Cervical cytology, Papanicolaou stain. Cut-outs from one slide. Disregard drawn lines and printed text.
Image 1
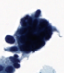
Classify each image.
This shows HSIL.
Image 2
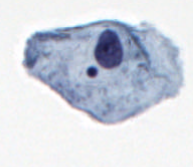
Interpretation: intermediate squamous cell(s).
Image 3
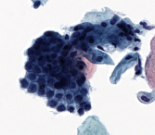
Interpretation: endocervical glandular cell(s).
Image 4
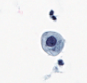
Interpretation: ASC-US.